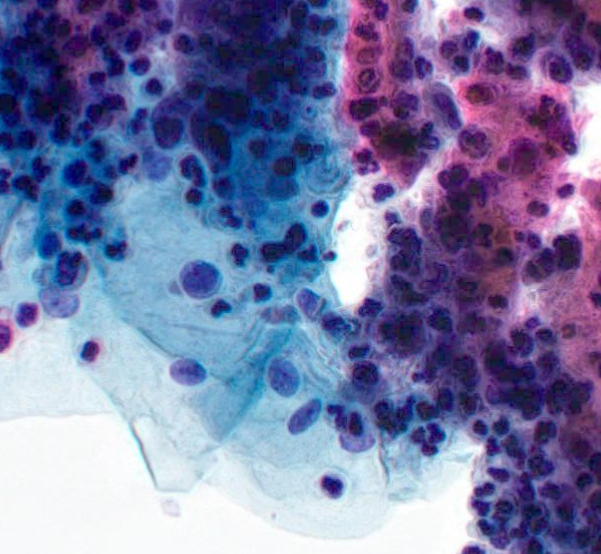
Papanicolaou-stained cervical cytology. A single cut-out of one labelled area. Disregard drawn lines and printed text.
Finding: squamous cell carcinoma (SCC)
Category: epithelial cell abnormality, squamous